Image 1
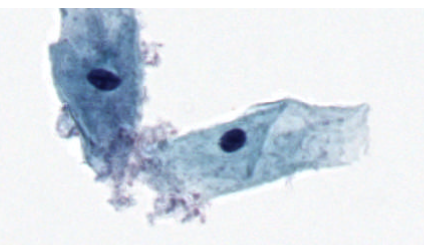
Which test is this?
Pap test, light microscopy.
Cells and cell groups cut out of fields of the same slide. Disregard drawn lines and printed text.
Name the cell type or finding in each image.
Read as Gardnerella vaginalis.
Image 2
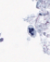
The finding here is polymorphonuclear neutrophil(s).
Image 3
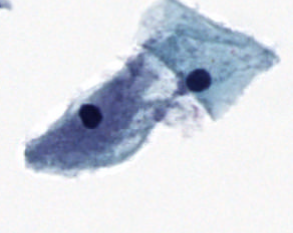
Gardnerella vaginalis. Category: organism.
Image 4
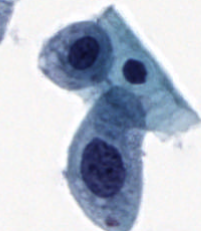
Read as atypical squamous cells of undetermined significance (ASC-US).
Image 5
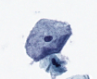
The finding here is Gardnerella vaginalis.
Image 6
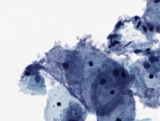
Read as Gardnerella vaginalis.
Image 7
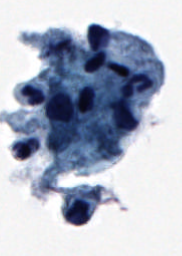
Read as polymorphonuclear neutrophil(s).
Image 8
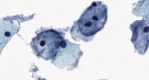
Seen here: Gardnerella vaginalis (category: organism).